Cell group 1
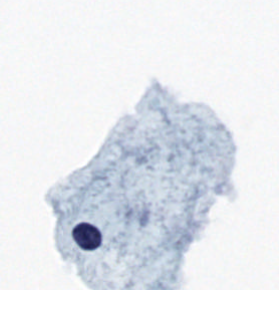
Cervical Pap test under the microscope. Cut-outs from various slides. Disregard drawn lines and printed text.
This shows Gardnerella vaginalis.
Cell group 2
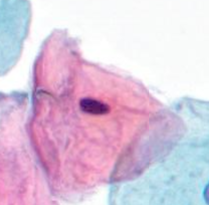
Superficial squamous cell(s). Category: normal cellular component.
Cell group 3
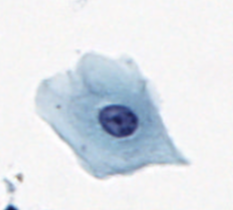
Intermediate squamous cell(s).
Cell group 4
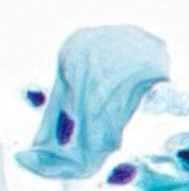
Intermediate squamous cell(s).